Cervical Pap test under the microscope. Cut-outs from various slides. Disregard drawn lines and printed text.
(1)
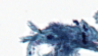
This shows shift in flora suggestive of bacterial vaginosis.
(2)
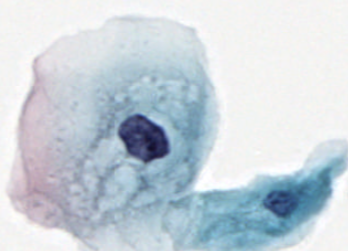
Squamous cell(s) with repair.
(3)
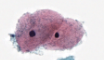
This shows superficial squamous cell(s).